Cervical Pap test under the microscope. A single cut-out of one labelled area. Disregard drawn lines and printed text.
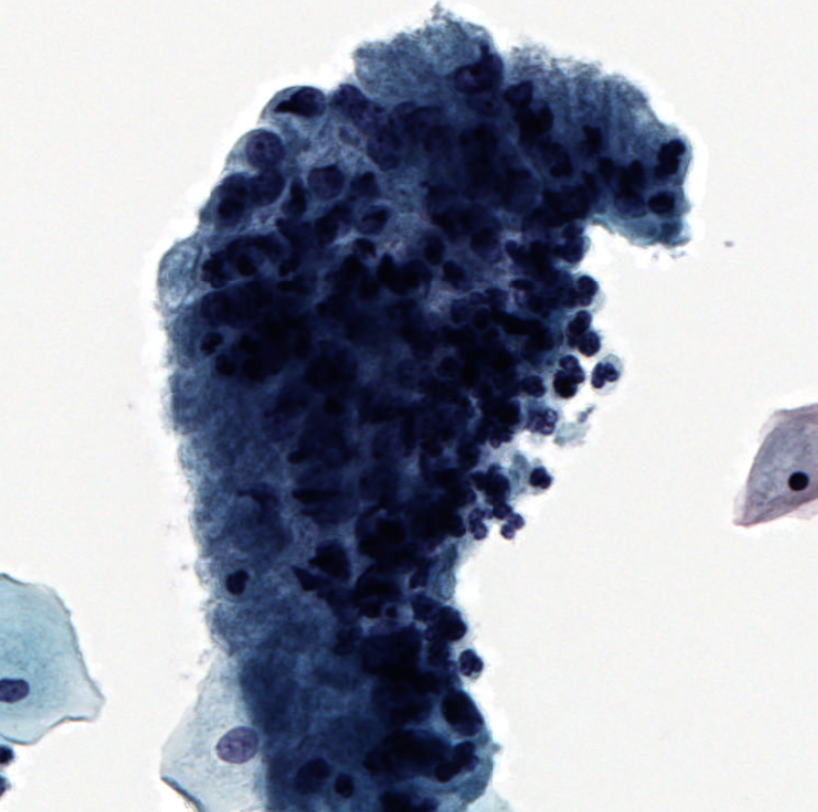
This shows endocervical glandular cell(s).